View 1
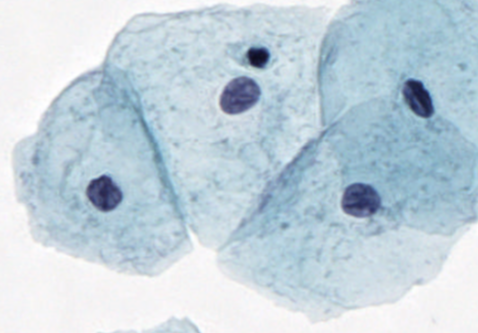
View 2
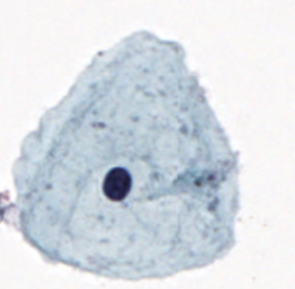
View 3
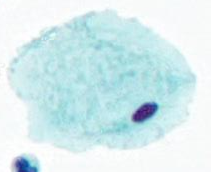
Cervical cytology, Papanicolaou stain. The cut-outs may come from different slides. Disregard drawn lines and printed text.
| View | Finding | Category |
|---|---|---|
| 1 | intermediate squamous cell(s) | normal cellular component |
| 2 | superficial squamous cell(s) | normal cellular component |
| 3 | superficial squamous cell(s) | normal cellular component |